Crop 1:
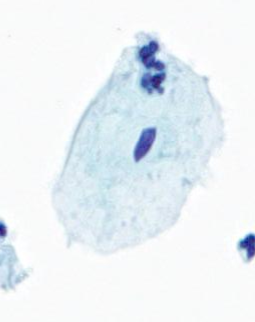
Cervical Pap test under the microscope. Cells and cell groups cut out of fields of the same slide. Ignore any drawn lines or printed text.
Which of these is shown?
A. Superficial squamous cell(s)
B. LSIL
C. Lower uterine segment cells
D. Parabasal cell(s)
A. Superficial squamous cell(s)
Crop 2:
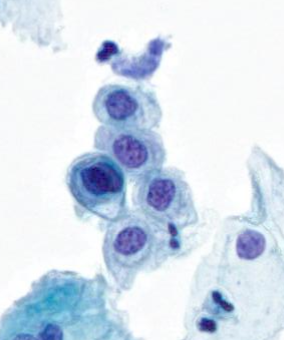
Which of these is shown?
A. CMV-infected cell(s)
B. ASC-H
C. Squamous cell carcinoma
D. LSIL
B. ASC-H